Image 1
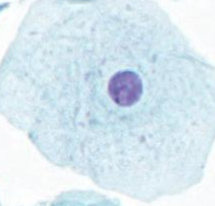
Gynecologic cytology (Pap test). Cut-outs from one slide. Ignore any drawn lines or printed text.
This shows intermediate squamous cell(s).
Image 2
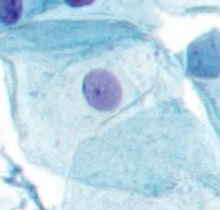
Intermediate squamous cell(s). Category: normal cellular component.
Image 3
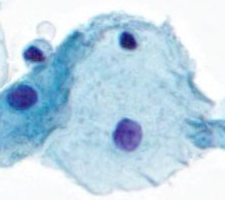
Interpretation: intermediate squamous cell(s).
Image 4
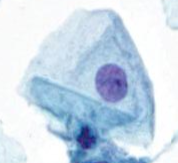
This shows intermediate squamous cell(s).
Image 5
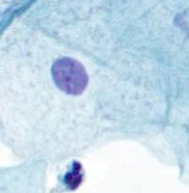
Read as intermediate squamous cell(s).